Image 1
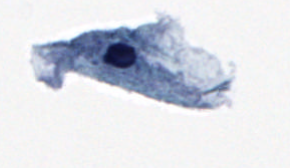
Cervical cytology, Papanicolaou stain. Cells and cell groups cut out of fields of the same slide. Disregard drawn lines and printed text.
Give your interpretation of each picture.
Interpretation: intermediate squamous cell(s).
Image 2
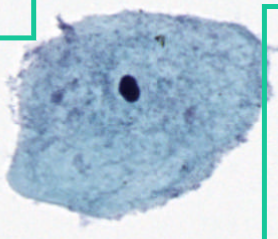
Seen here: Gardnerella vaginalis (category: organism).
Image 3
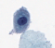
Read as parabasal cell(s).
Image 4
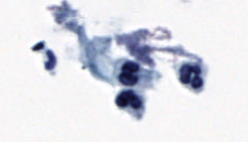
This shows polymorphonuclear neutrophil(s).
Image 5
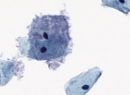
This shows Gardnerella vaginalis.
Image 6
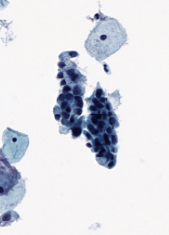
Interpretation: endocervical cell(s).